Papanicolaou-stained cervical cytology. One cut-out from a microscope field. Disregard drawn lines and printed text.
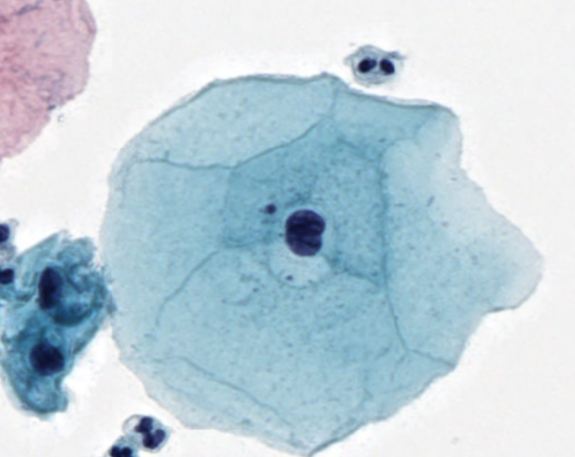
{"finding": "intermediate squamous cell(s)", "category": "normal cellular component"}